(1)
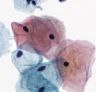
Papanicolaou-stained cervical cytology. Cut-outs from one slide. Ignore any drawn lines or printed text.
Superficial squamous cell(s).
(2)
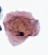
Read as superficial squamous cell(s).
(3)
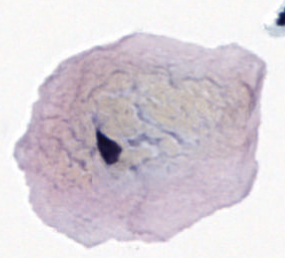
Superficial squamous cell(s). Category: normal cellular component.
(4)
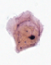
This shows superficial squamous cell(s).
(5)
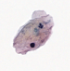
This shows superficial squamous cell(s).
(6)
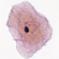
Interpretation: superficial squamous cell(s).
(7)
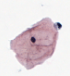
Seen here: superficial squamous cell(s) (category: normal cellular component).
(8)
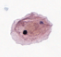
Seen here: superficial squamous cell(s) (category: normal cellular component).